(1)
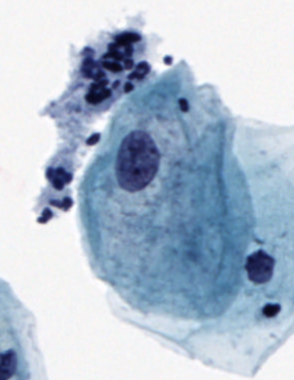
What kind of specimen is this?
Papanicolaou-stained cervical cytology.
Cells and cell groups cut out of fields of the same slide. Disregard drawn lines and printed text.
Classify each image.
Seen here: intermediate squamous cell(s) (category: normal cellular component).
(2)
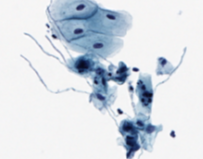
This shows Candida spp.
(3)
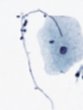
Candida spp.
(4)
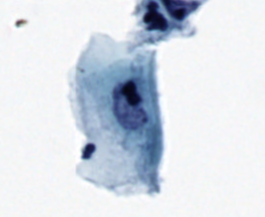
Intermediate squamous cell(s).
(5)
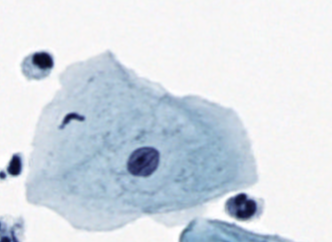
Read as intermediate squamous cell(s).